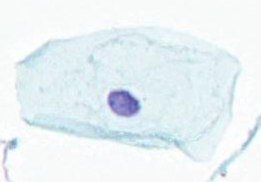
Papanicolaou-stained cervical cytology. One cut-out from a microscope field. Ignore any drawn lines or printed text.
{"finding": "intermediate squamous cell(s)", "category": "normal cellular component"}